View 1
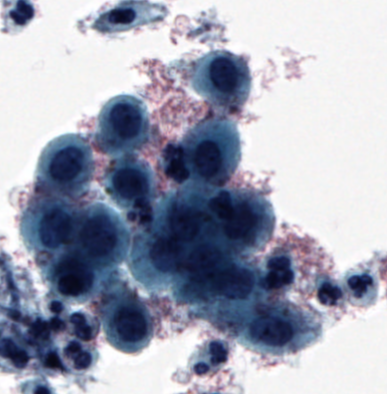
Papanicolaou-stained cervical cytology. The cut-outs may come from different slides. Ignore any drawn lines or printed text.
Read as parabasal cell(s).
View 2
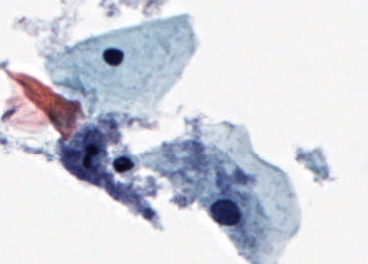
Intermediate squamous cell(s).